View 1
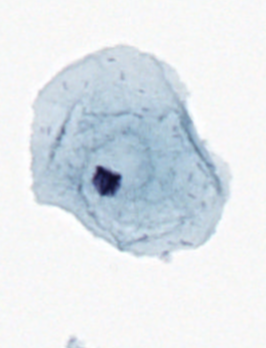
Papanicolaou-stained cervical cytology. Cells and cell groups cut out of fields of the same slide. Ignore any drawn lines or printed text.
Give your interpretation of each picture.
Interpretation: superficial squamous cell(s).
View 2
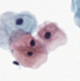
Superficial squamous cell(s).
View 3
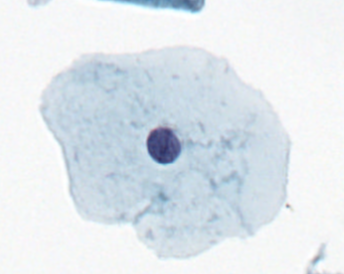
Interpretation: intermediate squamous cell(s).
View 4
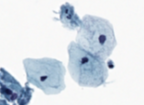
Interpretation: superficial squamous cell(s).